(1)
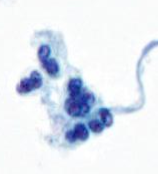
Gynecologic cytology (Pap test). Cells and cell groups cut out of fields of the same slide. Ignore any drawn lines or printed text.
Interpretation: polymorphonuclear neutrophil(s).
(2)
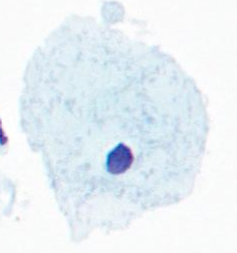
This shows intermediate squamous cell(s).
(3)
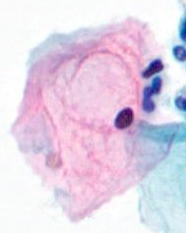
This shows superficial squamous cell(s).
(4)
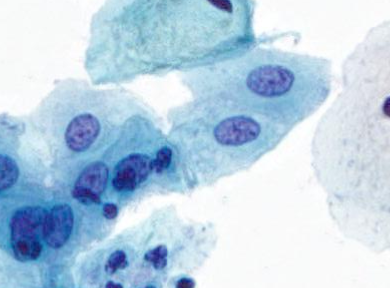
Squamous metaplasia.
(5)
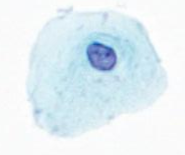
This shows intermediate squamous cell(s).